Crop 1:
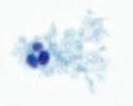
Pap test, light microscopy.
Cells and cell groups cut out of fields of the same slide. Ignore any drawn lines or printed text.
Polymorphonuclear neutrophil(s).
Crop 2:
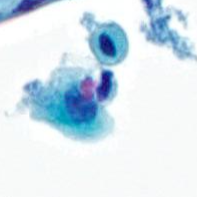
Squamous metaplasia. Category: non-neoplastic finding.
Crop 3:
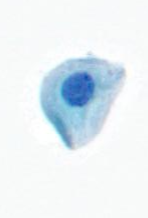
This shows squamous metaplasia.
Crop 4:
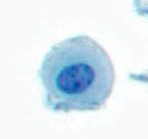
Seen here: parabasal cell(s) (category: normal cellular component).
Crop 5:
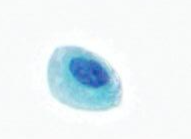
Read as parabasal cell(s).
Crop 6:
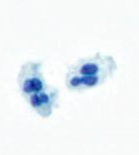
Polymorphonuclear neutrophil(s).